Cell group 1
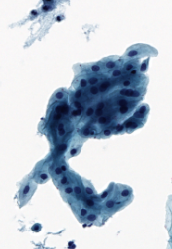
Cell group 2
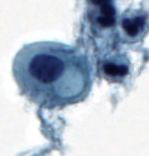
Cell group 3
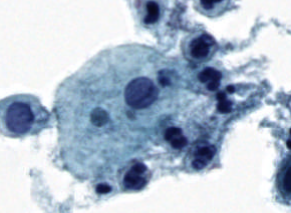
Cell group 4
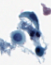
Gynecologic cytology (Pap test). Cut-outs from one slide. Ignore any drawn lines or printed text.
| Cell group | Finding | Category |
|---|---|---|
| 1 | parabasal cell(s) | normal cellular component |
| 2 | parabasal cell(s) | normal cellular component |
| 3 | intermediate squamous cell(s) | normal cellular component |
| 4 | parabasal cell(s) | normal cellular component |